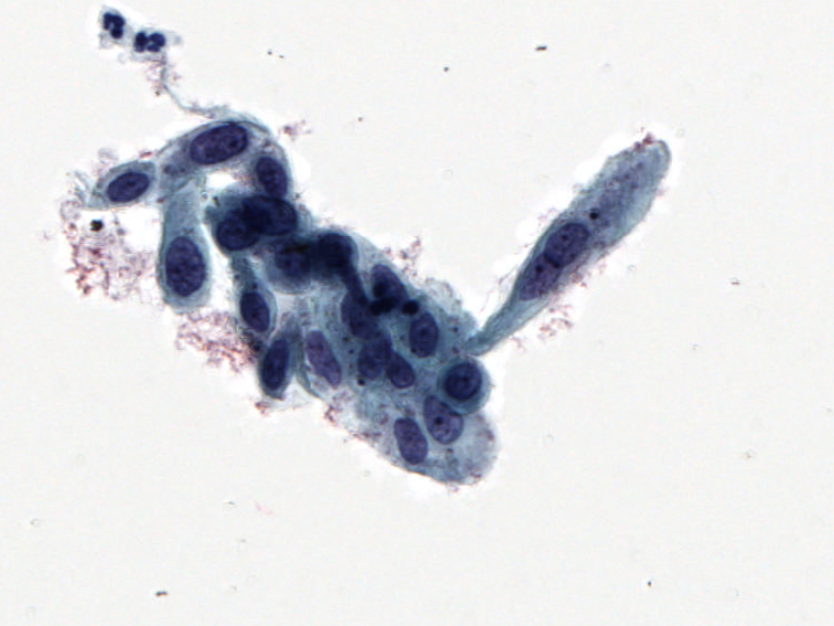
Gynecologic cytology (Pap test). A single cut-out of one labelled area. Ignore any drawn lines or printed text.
HSIL. Category: epithelial cell abnormality, squamous.